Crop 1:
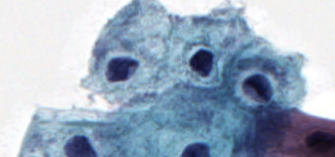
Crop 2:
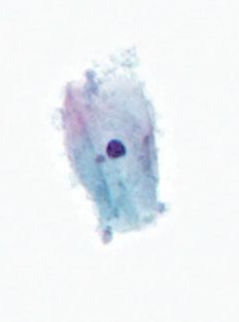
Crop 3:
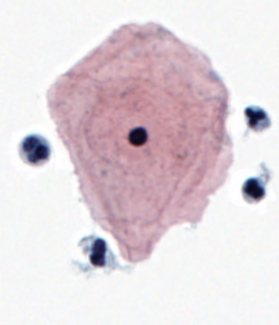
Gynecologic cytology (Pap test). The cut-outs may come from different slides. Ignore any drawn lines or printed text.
Crop 1: intermediate squamous cell(s)
Crop 2: superficial squamous cell(s)
Crop 3: superficial squamous cell(s)